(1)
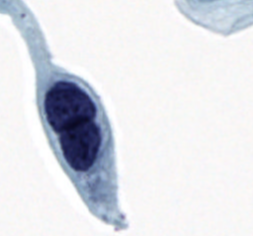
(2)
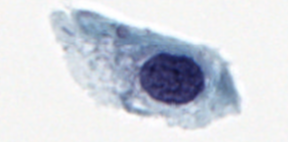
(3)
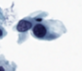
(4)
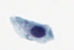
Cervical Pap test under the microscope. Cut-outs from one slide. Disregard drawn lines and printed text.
{"image_1": "ASC-H", "image_2": "LSIL", "image_3": "ASC-H", "image_4": "LSIL"}